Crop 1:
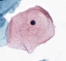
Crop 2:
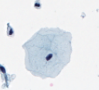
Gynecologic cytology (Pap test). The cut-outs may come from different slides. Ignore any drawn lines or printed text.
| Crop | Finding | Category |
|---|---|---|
| 1 | superficial squamous cell(s) | normal cellular component |
| 2 | intermediate squamous cell(s) | normal cellular component |